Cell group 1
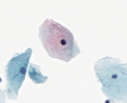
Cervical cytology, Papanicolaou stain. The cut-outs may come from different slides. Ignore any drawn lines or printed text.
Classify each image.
Superficial squamous cell(s). Category: normal cellular component.
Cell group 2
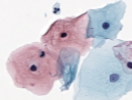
Read as superficial squamous cell(s).
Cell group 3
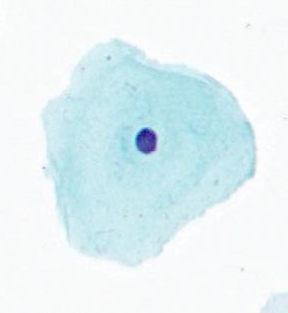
Read as superficial squamous cell(s).
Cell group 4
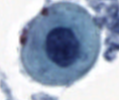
The finding here is parabasal cell(s).